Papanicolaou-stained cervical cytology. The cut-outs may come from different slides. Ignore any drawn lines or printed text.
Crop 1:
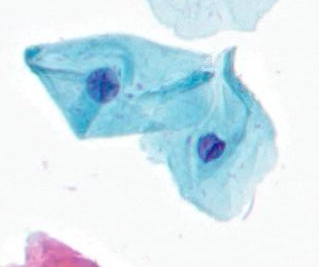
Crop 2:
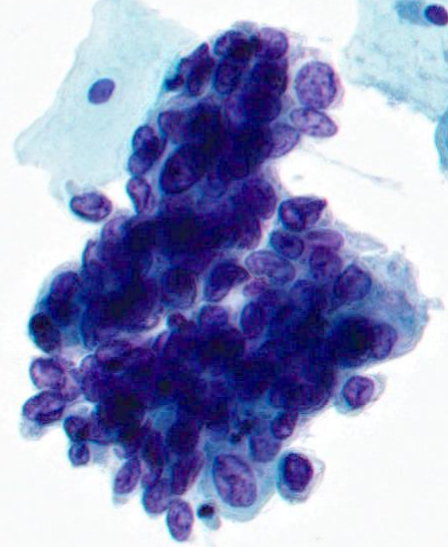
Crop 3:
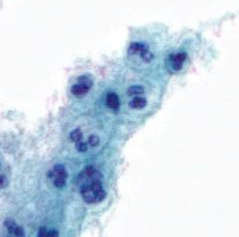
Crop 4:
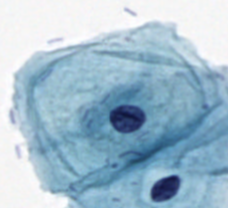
{"crop_1": "intermediate squamous cell(s)", "crop_2": "HSIL", "crop_3": "neutrophil(s)", "crop_4": "intermediate squamous cell(s)"}